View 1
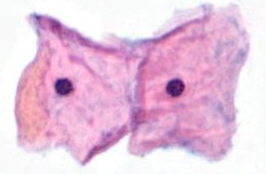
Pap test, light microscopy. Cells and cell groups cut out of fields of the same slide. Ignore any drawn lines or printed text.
Superficial squamous cell(s).
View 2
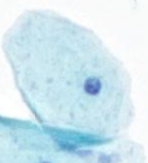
This shows intermediate squamous cell(s).
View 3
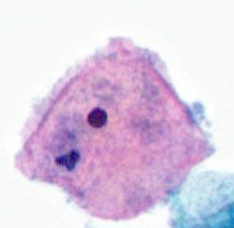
Read as superficial squamous cell(s).
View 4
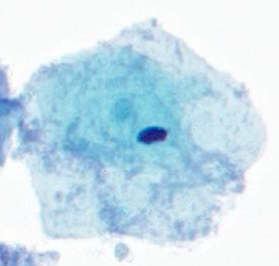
Seen here: Gardnerella vaginalis (shift in flora suggestive of bacterial vaginosis) (category: organism).
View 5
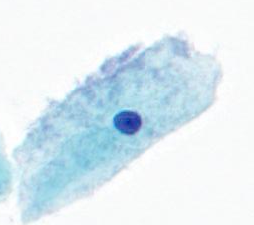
Gardnerella vaginalis (shift in flora suggestive of bacterial vaginosis). Category: organism.